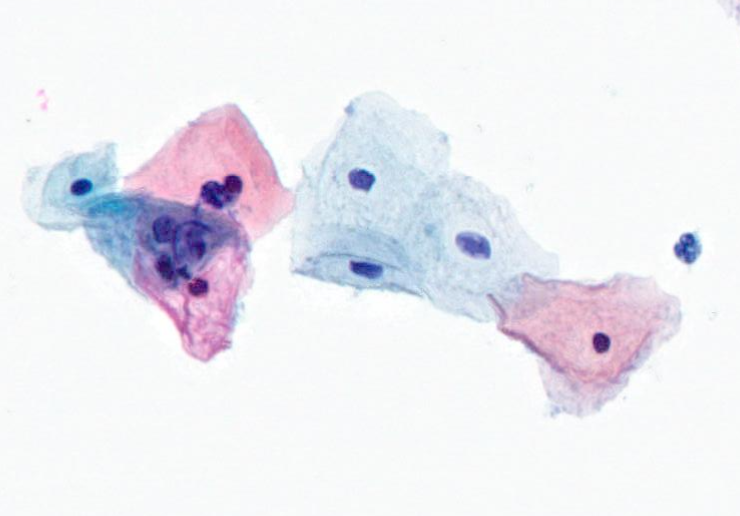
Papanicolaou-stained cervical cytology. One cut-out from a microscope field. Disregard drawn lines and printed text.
The finding here is superficial squamous cell(s).